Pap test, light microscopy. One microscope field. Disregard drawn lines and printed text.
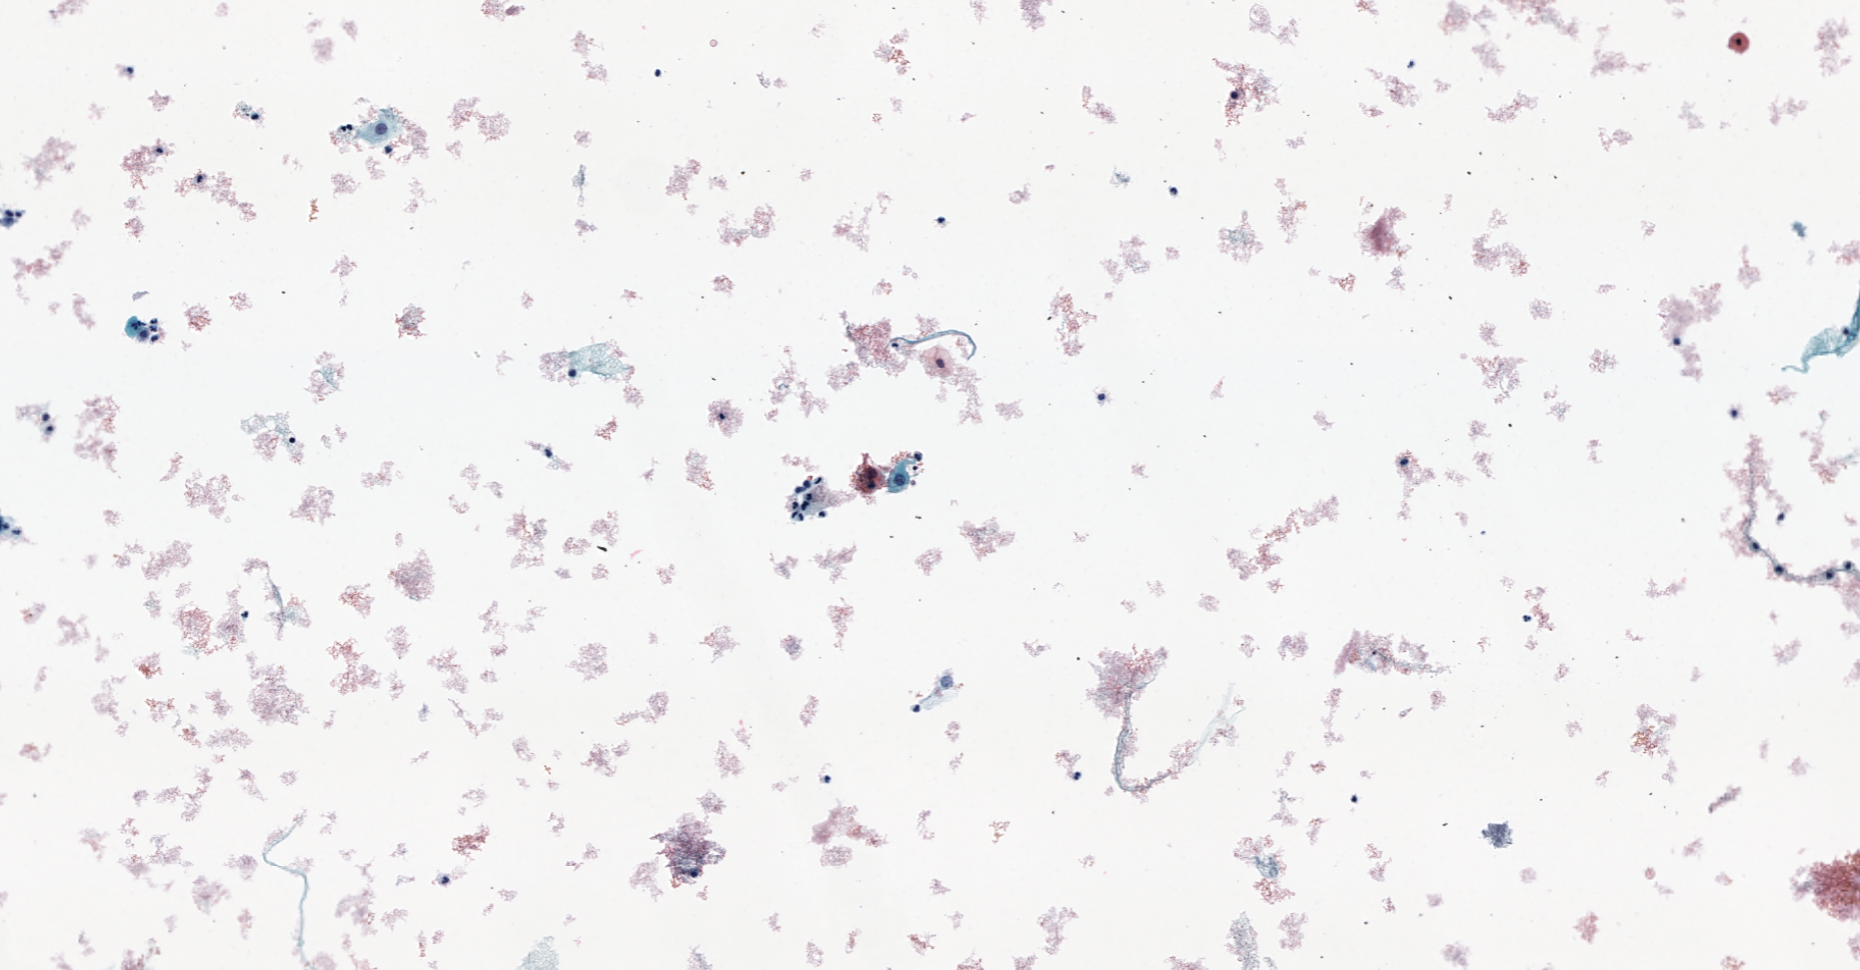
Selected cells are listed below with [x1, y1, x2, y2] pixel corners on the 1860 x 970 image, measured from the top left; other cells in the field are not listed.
1. Atypical squamous cells of undetermined significance (ASC-US): [112, 295, 156, 352]
2. Squamous cell carcinoma (SCC): [780, 344, 991, 606]
3. Lymphocyte(s): [1081, 375, 1129, 426]
4. Polymorphonuclear neutrophil(s): [1379, 433, 1438, 492]